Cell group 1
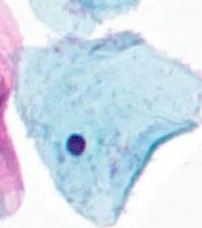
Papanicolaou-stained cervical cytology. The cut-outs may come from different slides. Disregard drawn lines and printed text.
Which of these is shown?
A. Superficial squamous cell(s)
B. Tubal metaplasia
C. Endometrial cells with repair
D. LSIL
A. Superficial squamous cell(s)
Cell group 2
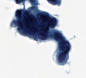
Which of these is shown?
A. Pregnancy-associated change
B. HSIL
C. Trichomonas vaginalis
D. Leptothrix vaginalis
B. HSIL
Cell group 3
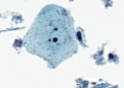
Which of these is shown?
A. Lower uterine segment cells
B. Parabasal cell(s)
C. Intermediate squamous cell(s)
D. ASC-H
C. Intermediate squamous cell(s)